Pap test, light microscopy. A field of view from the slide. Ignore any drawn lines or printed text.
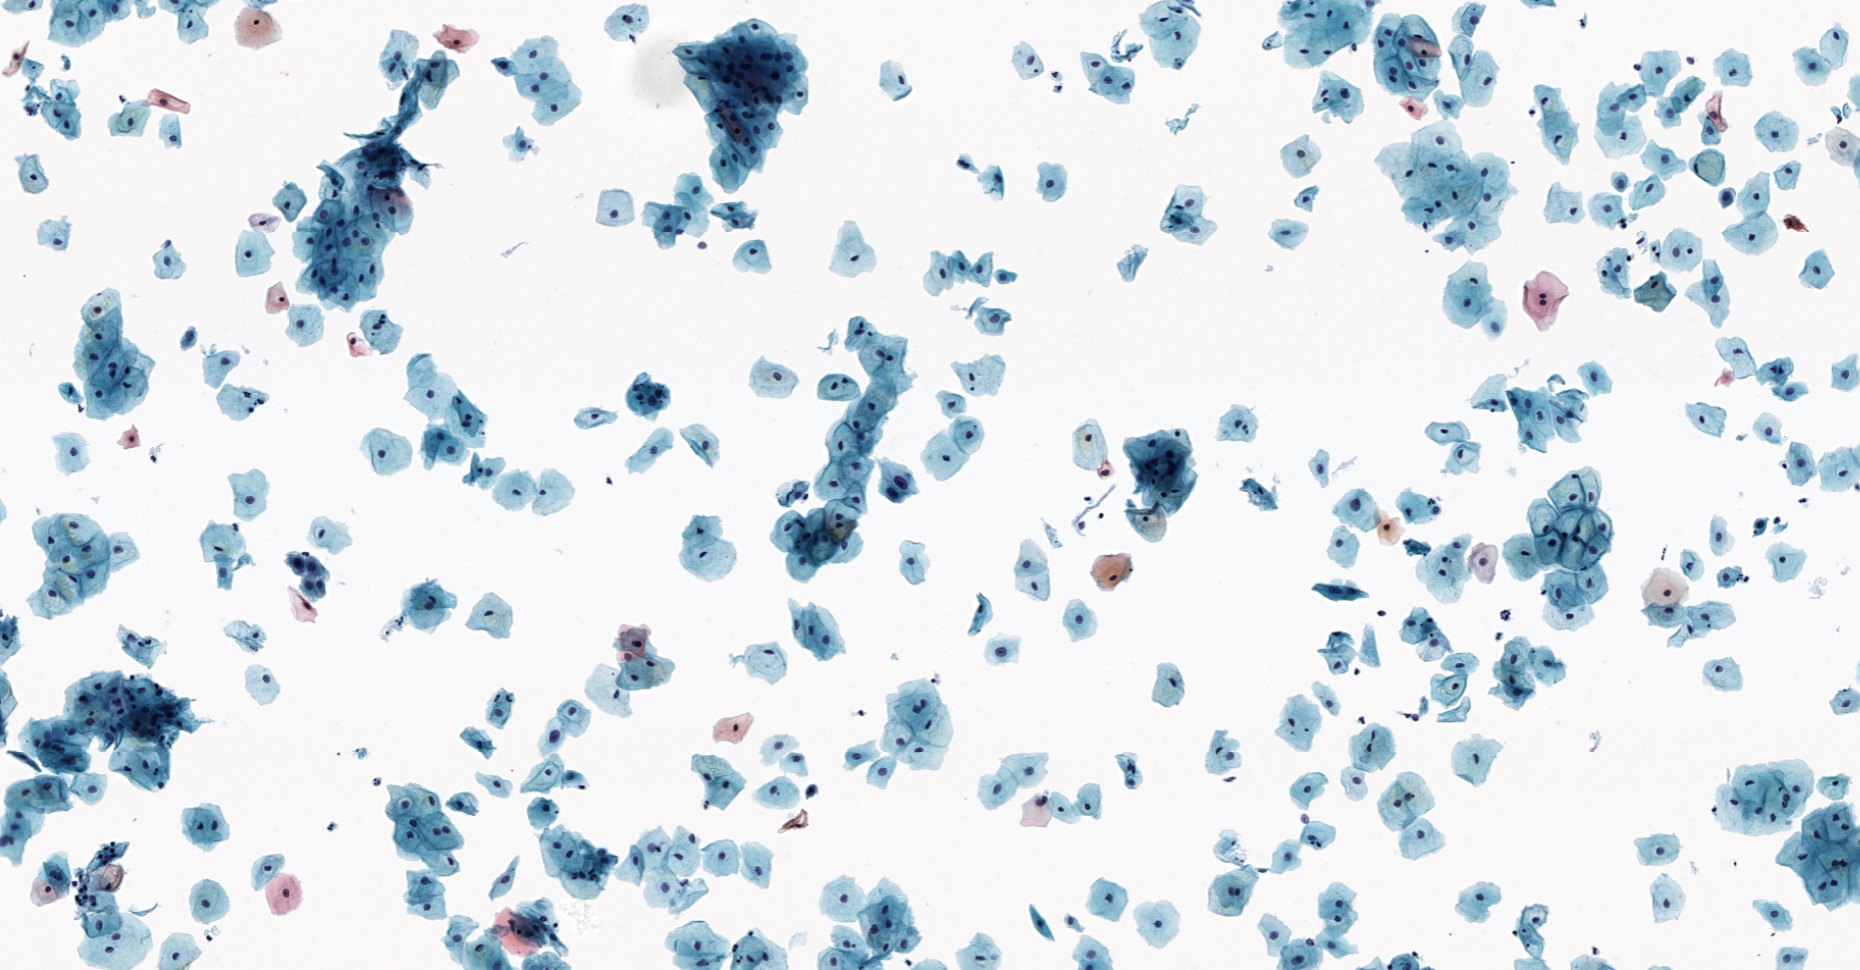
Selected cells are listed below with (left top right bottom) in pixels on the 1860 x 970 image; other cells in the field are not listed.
1. Atypical squamous cells of undetermined significance (ASC-US): (525 706 579 758)
2. LSIL: (839 434 942 528)